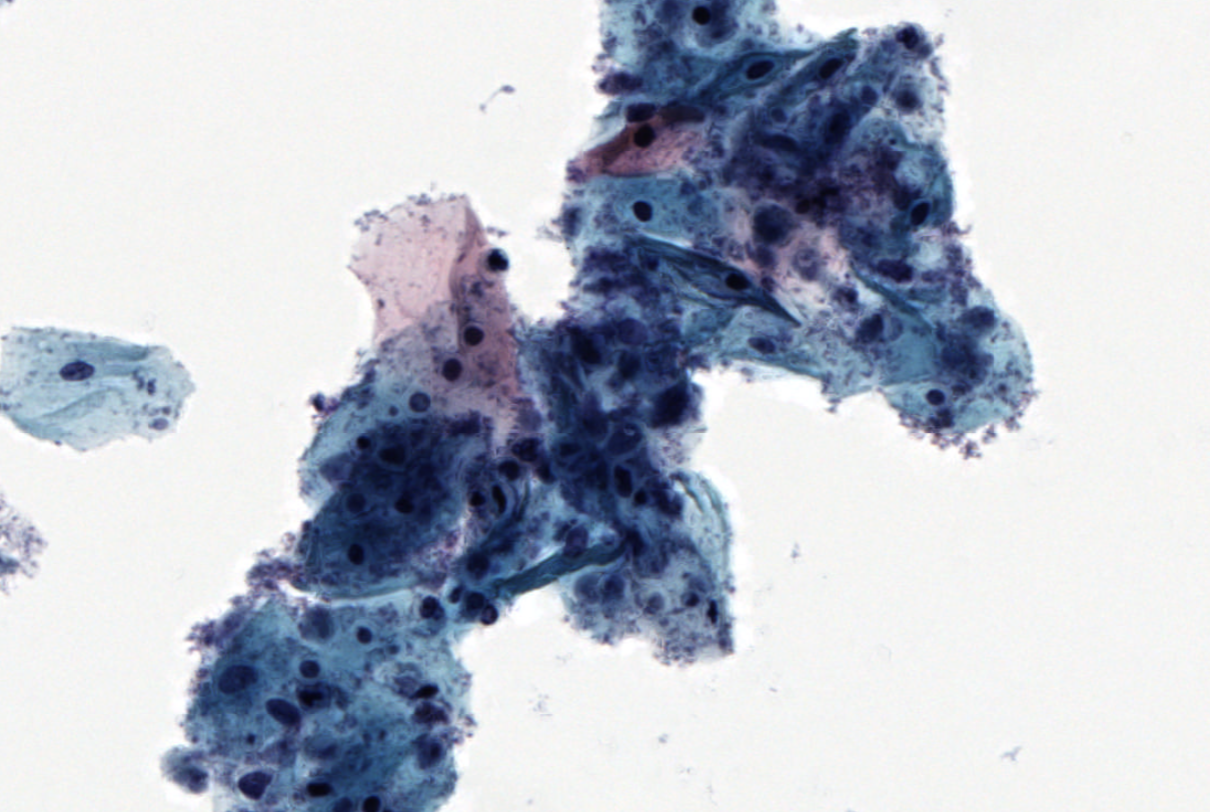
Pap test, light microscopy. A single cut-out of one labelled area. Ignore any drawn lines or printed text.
Seen here: Gardnerella vaginalis (category: organism).